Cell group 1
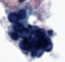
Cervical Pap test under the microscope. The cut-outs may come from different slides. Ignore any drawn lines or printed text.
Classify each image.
This shows endometrial cells.
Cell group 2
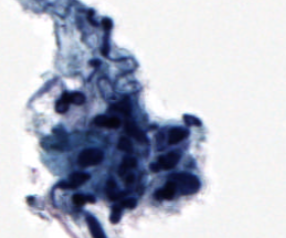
Interpretation: neutrophil(s).
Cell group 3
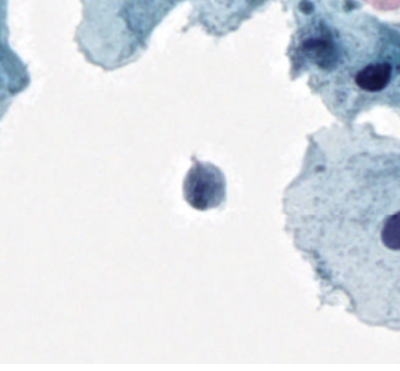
The finding here is Trichomonas vaginalis.
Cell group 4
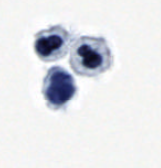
Neutrophil(s).
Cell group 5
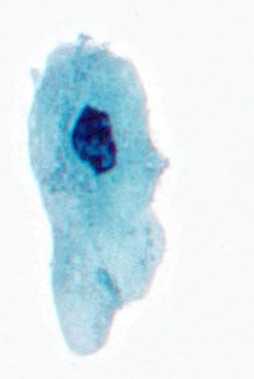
Seen here: LSIL (category: epithelial cell abnormality, squamous).
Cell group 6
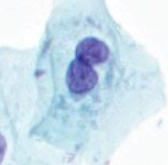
The finding here is ASC-US.
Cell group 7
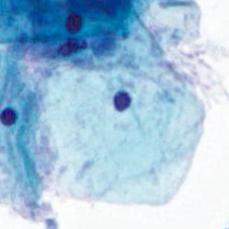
Read as shift in flora suggestive of bacterial vaginosis.
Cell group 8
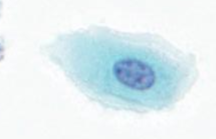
Seen here: squamous metaplasia (category: non-neoplastic finding).